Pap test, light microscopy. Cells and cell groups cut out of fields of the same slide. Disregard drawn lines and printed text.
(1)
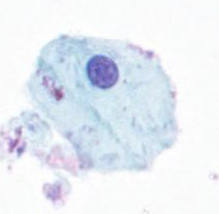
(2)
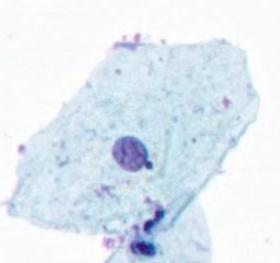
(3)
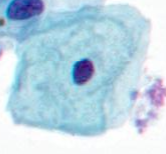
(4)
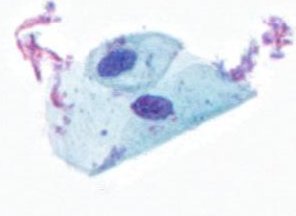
{"image_1": "intermediate squamous cell(s)", "image_2": "intermediate squamous cell(s)", "image_3": "superficial squamous cell(s)", "image_4": "ASC-US"}